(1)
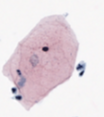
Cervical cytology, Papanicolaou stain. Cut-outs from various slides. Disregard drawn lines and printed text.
{"finding": "superficial squamous cell(s)", "category": "normal cellular component"}
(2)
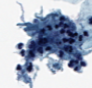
{"finding": "neutrophil(s)"}
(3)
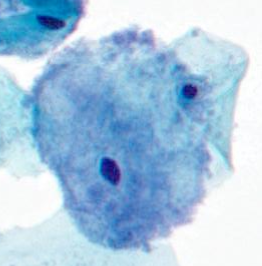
{"finding": "Gardnerella vaginalis", "category": "organism"}
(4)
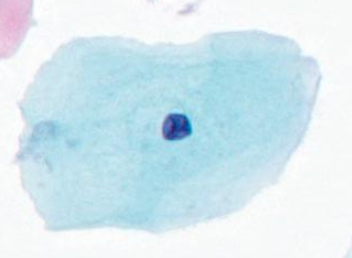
{"finding": "superficial squamous cell(s)", "category": "normal cellular component"}
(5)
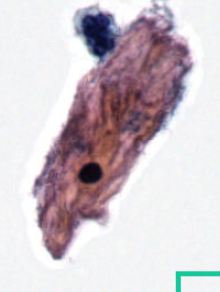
{"finding": "superficial squamous cell(s)", "category": "normal cellular component"}